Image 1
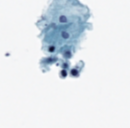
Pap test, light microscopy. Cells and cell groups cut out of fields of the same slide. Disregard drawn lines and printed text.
Read as Trichomonas vaginalis.
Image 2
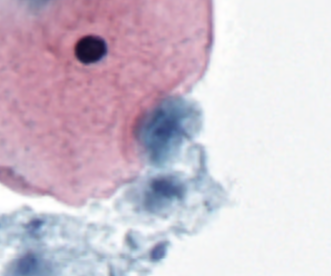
Read as Trichomonas vaginalis.
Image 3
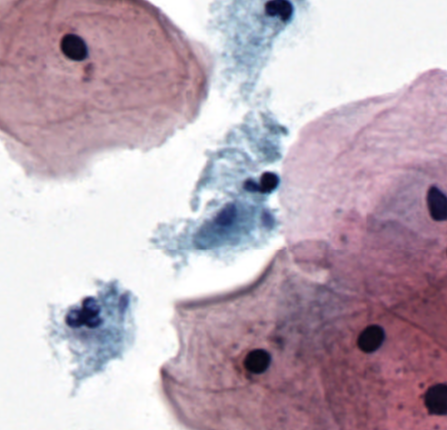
Seen here: Trichomonas vaginalis (category: organism).
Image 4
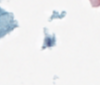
This shows Trichomonas vaginalis.